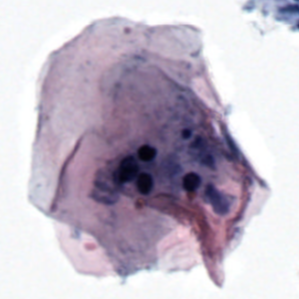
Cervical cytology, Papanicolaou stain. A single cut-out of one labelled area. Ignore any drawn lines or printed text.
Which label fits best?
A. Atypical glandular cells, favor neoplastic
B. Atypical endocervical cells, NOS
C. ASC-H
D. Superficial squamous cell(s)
D. Superficial squamous cell(s)